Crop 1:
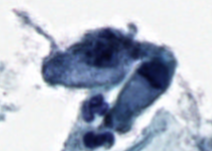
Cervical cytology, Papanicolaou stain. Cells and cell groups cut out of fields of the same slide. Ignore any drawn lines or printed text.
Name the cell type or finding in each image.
This shows endocervical glandular cell(s).
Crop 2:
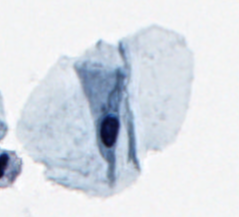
Superficial squamous cell(s). Category: normal cellular component.
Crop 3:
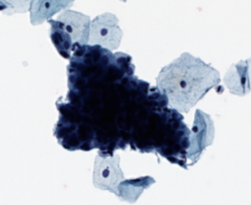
Read as parabasal cell(s).
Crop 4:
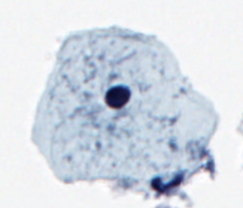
Superficial squamous cell(s). Category: normal cellular component.
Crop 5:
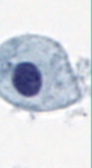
This shows parabasal cell(s).
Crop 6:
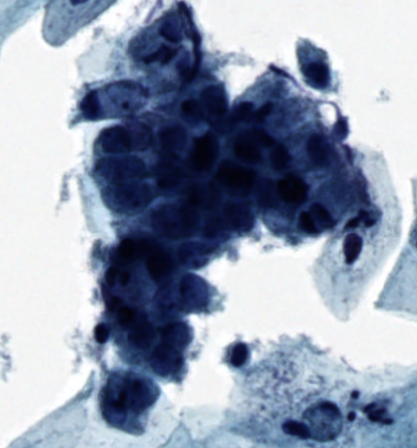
Endocervical glandular cell(s).